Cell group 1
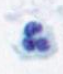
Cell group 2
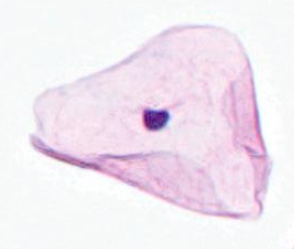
Cervical cytology, Papanicolaou stain.
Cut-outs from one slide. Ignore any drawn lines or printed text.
Cell group 1: polymorphonuclear neutrophil(s)
Cell group 2: superficial squamous cell(s)